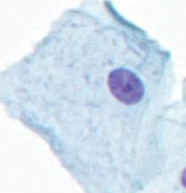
Pap test, light microscopy.
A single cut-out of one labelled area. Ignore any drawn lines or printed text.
This shows intermediate squamous cell(s).